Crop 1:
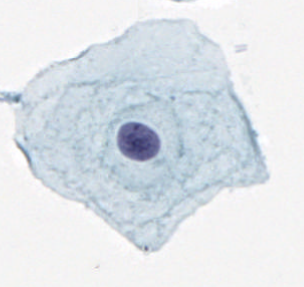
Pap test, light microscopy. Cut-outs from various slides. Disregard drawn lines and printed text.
Finding: intermediate squamous cell(s)
Category: normal cellular component
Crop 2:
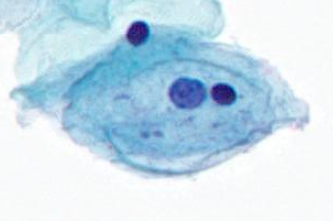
Finding: intermediate squamous cell(s)
Category: normal cellular component
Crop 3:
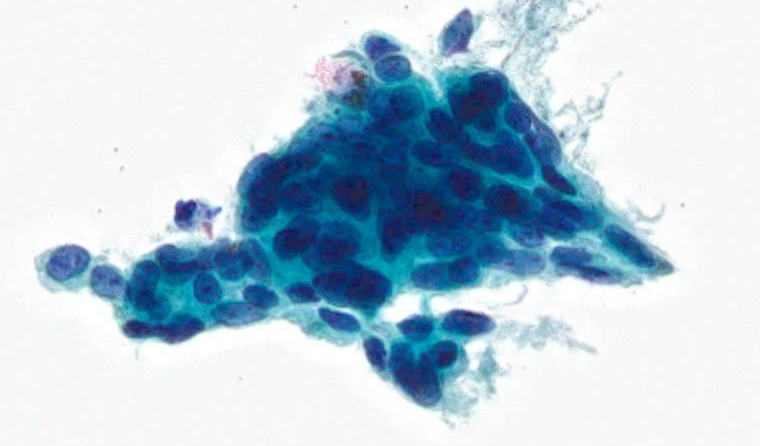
Finding: ASC-H
Category: epithelial cell abnormality, squamous
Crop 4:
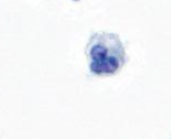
Finding: polymorphonuclear neutrophil(s)
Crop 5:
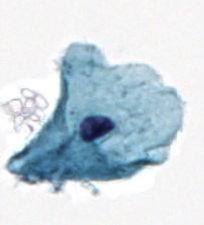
Finding: intermediate squamous cell(s)
Category: normal cellular component
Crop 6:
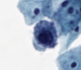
Finding: ASC-H
Category: epithelial cell abnormality, squamous